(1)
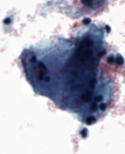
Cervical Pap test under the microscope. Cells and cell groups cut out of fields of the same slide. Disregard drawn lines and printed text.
Shift in flora suggestive of bacterial vaginosis.
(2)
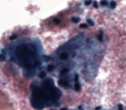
Shift in flora suggestive of bacterial vaginosis. Category: organism.